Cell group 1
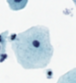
Pap test, light microscopy.
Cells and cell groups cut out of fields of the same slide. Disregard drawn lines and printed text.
Interpretation: intermediate squamous cell(s).
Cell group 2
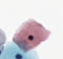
Superficial squamous cell(s). Category: normal cellular component.
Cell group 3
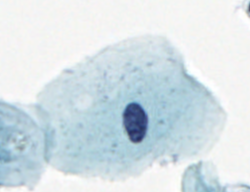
Intermediate squamous cell(s).
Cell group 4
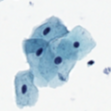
Read as intermediate squamous cell(s).
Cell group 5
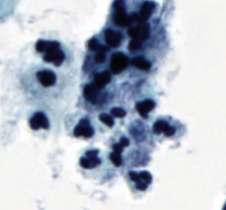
Interpretation: neutrophil(s).
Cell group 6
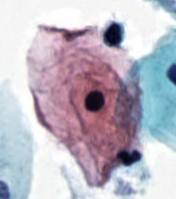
Interpretation: superficial squamous cell(s).
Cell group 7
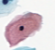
Superficial squamous cell(s).
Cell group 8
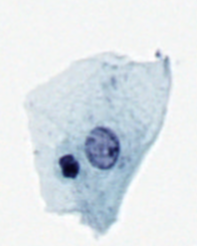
Read as intermediate squamous cell(s).